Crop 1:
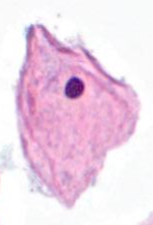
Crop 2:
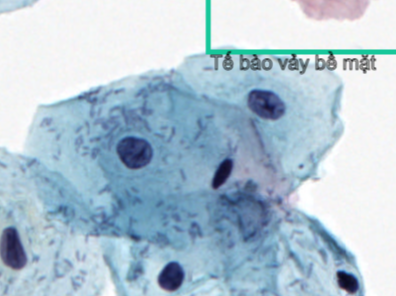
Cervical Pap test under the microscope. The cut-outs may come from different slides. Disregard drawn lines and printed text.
{"crop_1": "superficial squamous cell(s)", "crop_2": "intermediate squamous cell(s)"}